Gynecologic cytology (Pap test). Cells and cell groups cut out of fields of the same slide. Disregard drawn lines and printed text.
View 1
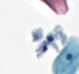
Read as Trichomonas vaginalis.
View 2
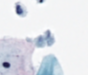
Interpretation: Trichomonas vaginalis.
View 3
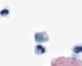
Seen here: Trichomonas vaginalis (category: organism).
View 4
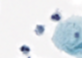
Trichomonas vaginalis.
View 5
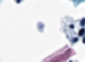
This shows Trichomonas vaginalis.